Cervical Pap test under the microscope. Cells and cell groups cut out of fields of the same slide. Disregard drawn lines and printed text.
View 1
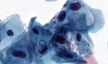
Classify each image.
Seen here: LSIL (category: epithelial cell abnormality, squamous).
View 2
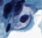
Read as LSIL.
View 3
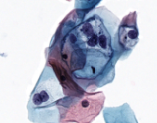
LSIL.
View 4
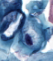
This shows LSIL.